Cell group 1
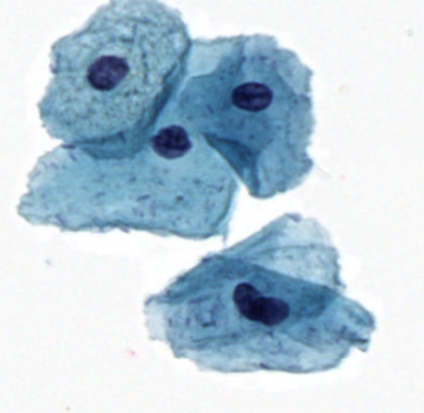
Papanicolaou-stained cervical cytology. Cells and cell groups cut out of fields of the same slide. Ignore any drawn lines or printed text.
Read as intermediate squamous cell(s).
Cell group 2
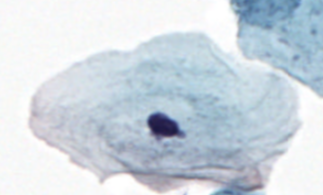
This shows superficial squamous cell(s).
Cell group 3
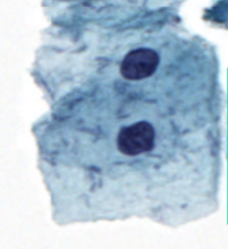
Intermediate squamous cell(s).
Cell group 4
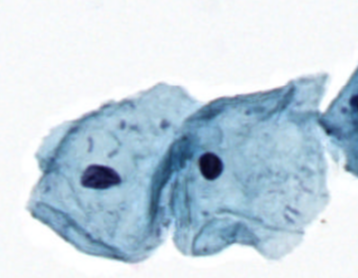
This shows intermediate squamous cell(s).
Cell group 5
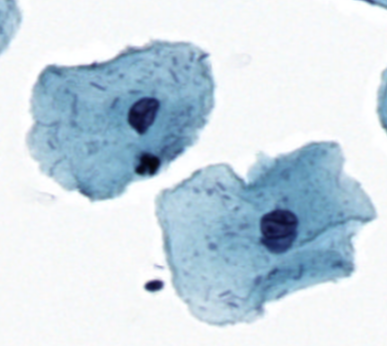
The finding here is intermediate squamous cell(s).
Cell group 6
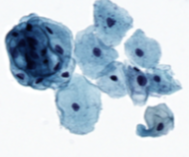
This shows intermediate squamous cell(s).
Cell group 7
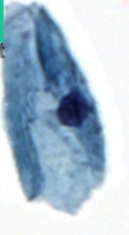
Read as intermediate squamous cell(s).
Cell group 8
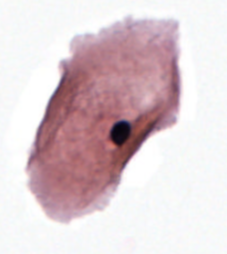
The finding here is superficial squamous cell(s).